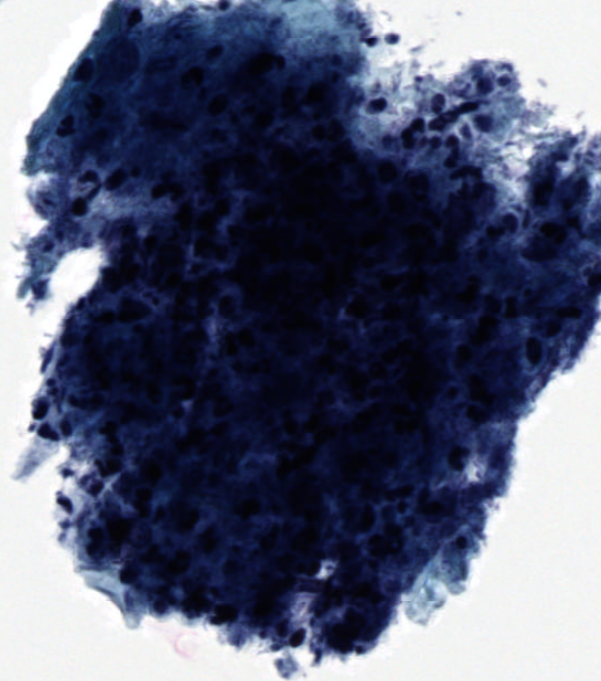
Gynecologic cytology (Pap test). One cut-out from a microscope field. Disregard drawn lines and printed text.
This shows neutrophil(s).